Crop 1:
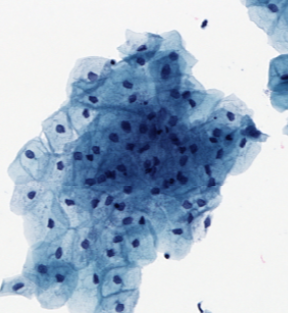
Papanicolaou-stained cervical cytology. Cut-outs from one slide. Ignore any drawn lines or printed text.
Finding: intermediate squamous cell(s)
Category: normal cellular component
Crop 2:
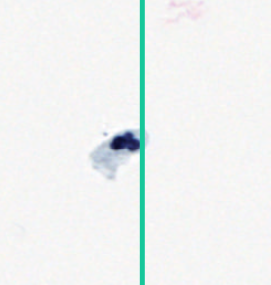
Finding: polymorphonuclear neutrophil(s)
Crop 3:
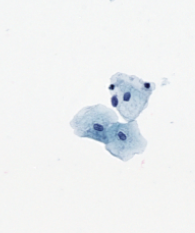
Finding: intermediate squamous cell(s)
Category: normal cellular component
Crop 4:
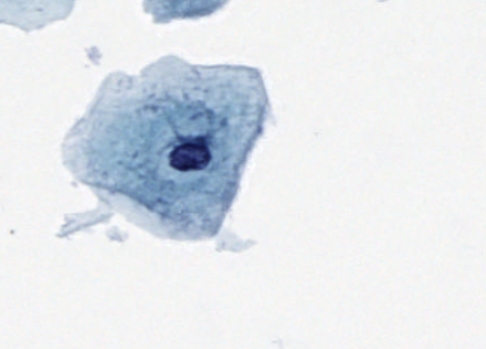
Finding: intermediate squamous cell(s)
Category: normal cellular component
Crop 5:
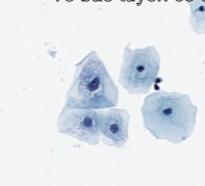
Finding: intermediate squamous cell(s)
Category: normal cellular component
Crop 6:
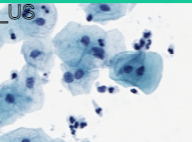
Finding: intermediate squamous cell(s)
Category: normal cellular component